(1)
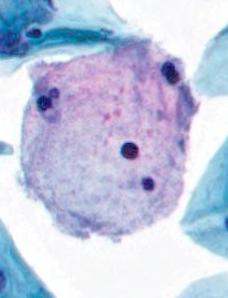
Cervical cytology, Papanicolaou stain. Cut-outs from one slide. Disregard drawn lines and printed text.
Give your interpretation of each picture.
This shows Gardnerella vaginalis (shift in flora suggestive of bacterial vaginosis).
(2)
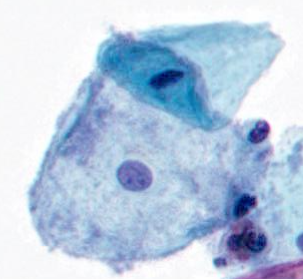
Interpretation: Gardnerella vaginalis (shift in flora suggestive of bacterial vaginosis).
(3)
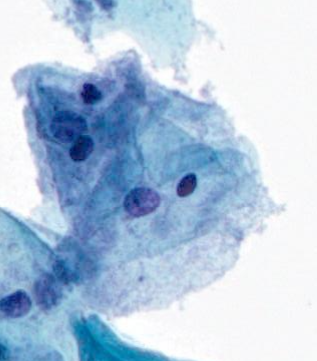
Seen here: Gardnerella vaginalis (shift in flora suggestive of bacterial vaginosis) (category: organism).
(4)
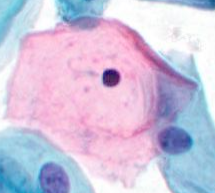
Superficial squamous cell(s). Category: normal cellular component.
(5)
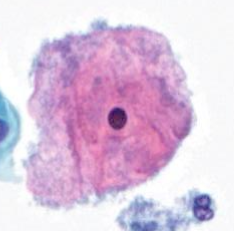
Read as superficial squamous cell(s).
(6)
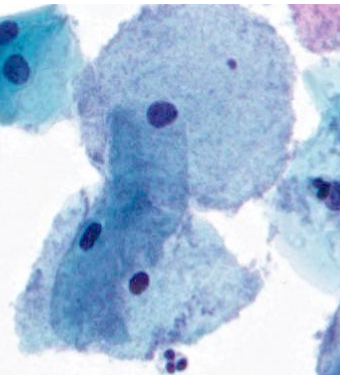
Read as Gardnerella vaginalis (shift in flora suggestive of bacterial vaginosis).
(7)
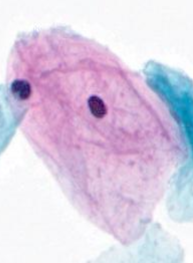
Read as superficial squamous cell(s).
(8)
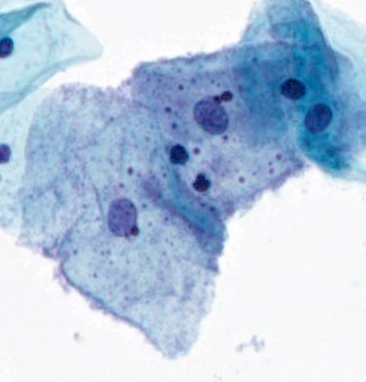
The finding here is Gardnerella vaginalis (shift in flora suggestive of bacterial vaginosis).